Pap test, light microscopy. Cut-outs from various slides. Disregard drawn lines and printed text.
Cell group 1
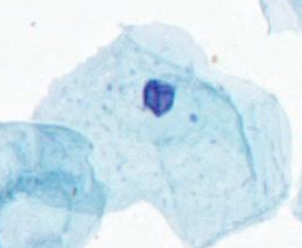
Finding: intermediate squamous cell(s)
Category: normal cellular component
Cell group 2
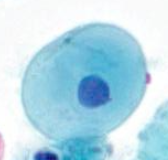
Finding: intermediate squamous cell(s)
Category: normal cellular component
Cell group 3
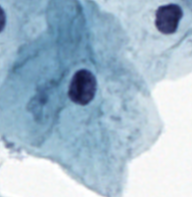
Finding: intermediate squamous cell(s)
Category: normal cellular component